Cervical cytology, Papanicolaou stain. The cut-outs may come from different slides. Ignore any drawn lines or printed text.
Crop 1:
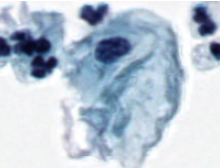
{"finding": "superficial squamous cell(s)", "category": "normal cellular component"}
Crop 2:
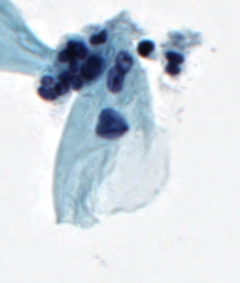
{"finding": "intermediate squamous cell(s)", "category": "normal cellular component"}